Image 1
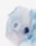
Papanicolaou-stained cervical cytology.
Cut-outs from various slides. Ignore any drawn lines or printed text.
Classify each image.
Squamous cell(s) with a perinuclear halo.
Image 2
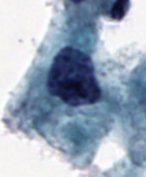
This shows intermediate squamous cell(s).
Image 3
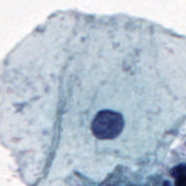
The finding here is intermediate squamous cell(s).
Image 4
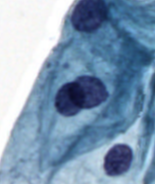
The finding here is intermediate squamous cell(s).
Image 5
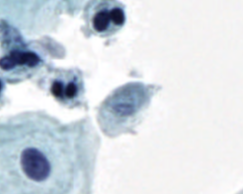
The finding here is Trichomonas vaginalis.
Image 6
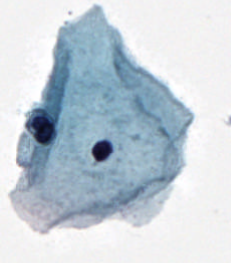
Read as superficial squamous cell(s).
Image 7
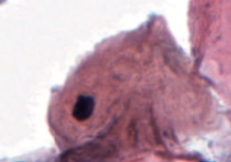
Interpretation: superficial squamous cell(s).
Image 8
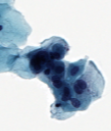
The finding here is squamous metaplasia.